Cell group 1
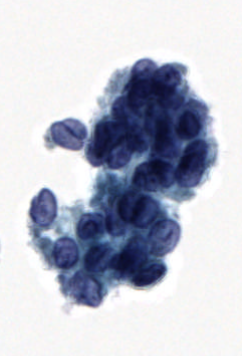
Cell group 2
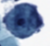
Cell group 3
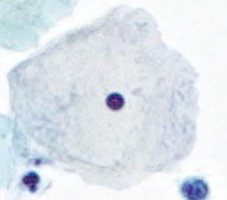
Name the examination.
Pap test, light microscopy.
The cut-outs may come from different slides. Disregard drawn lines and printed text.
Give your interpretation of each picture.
Cell group 1: HSIL
Cell group 2: Gardnerella vaginalis
Cell group 3: superficial squamous cell(s)